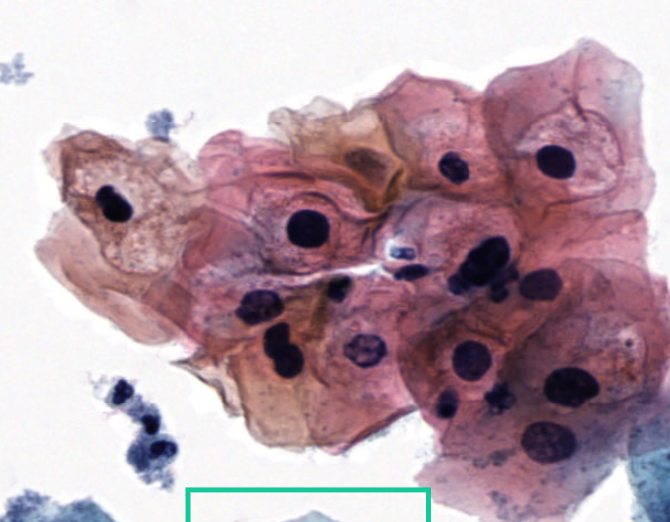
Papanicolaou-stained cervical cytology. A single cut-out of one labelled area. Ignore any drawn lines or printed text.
Finding: low-grade squamous intraepithelial lesion (LSIL)
Category: epithelial cell abnormality, squamous